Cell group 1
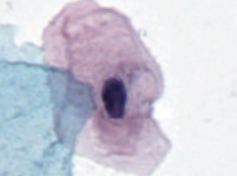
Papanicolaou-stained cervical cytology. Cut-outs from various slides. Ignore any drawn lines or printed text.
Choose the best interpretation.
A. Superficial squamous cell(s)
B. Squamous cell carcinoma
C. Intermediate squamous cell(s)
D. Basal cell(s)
A. Superficial squamous cell(s)
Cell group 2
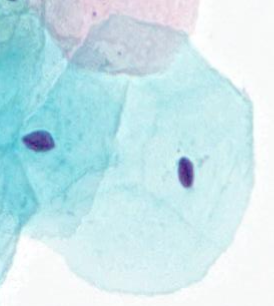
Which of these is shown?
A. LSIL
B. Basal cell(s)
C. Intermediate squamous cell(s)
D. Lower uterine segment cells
C. Intermediate squamous cell(s)
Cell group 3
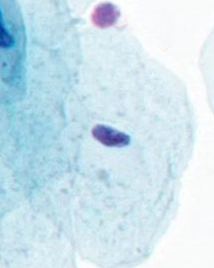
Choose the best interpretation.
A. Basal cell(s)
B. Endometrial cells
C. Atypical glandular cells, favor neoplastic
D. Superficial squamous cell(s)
D. Superficial squamous cell(s)